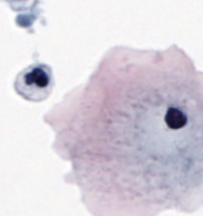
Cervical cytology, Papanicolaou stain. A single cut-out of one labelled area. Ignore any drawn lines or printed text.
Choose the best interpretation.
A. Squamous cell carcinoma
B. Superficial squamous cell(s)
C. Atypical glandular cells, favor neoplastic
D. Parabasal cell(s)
B. Superficial squamous cell(s)